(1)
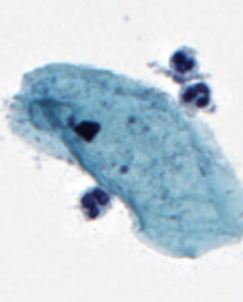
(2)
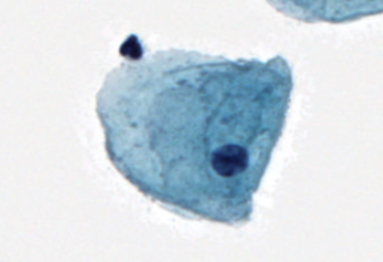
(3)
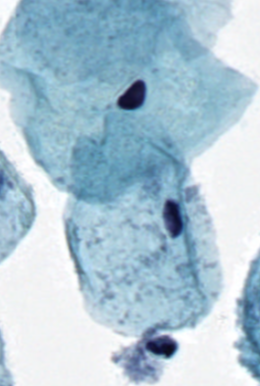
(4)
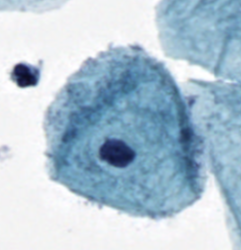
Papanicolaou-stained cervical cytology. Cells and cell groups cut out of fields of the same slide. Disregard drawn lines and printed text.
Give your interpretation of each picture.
Image 1: superficial squamous cell(s)
Image 2: intermediate squamous cell(s)
Image 3: intermediate squamous cell(s)
Image 4: intermediate squamous cell(s)